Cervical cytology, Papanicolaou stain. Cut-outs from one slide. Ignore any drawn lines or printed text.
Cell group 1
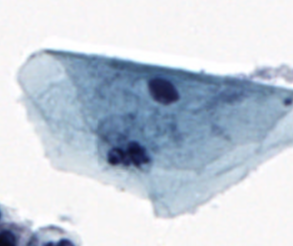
Seen here: intermediate squamous cell(s) (category: normal cellular component).
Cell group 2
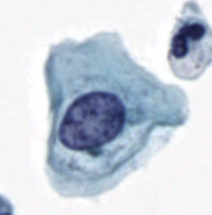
LSIL.